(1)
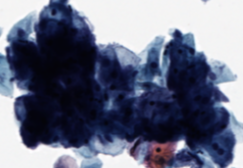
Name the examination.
Cervical cytology, Papanicolaou stain.
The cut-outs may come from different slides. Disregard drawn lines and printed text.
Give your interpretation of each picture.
Seen here: Gardnerella vaginalis (shift in flora suggestive of bacterial vaginosis) (category: organism).
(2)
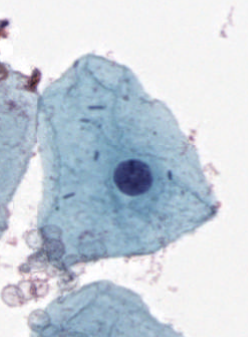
Seen here: intermediate squamous cell(s) (category: normal cellular component).
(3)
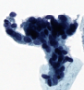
Seen here: high-grade squamous intraepithelial lesion (HSIL) (category: epithelial cell abnormality, squamous).
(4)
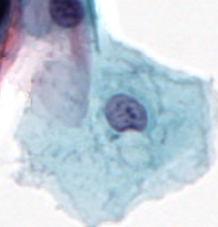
This shows intermediate squamous cell(s).
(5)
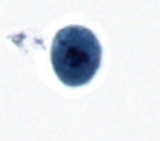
Seen here: squamous metaplasia (category: non-neoplastic finding).
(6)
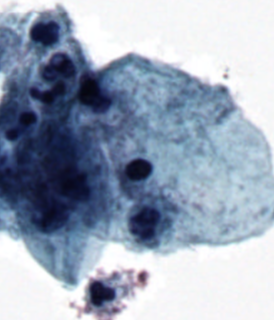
The finding here is superficial squamous cell(s).